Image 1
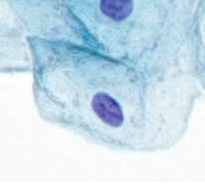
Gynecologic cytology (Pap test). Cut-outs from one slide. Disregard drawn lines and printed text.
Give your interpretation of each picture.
Interpretation: intermediate squamous cell(s).
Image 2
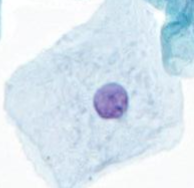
Interpretation: intermediate squamous cell(s).